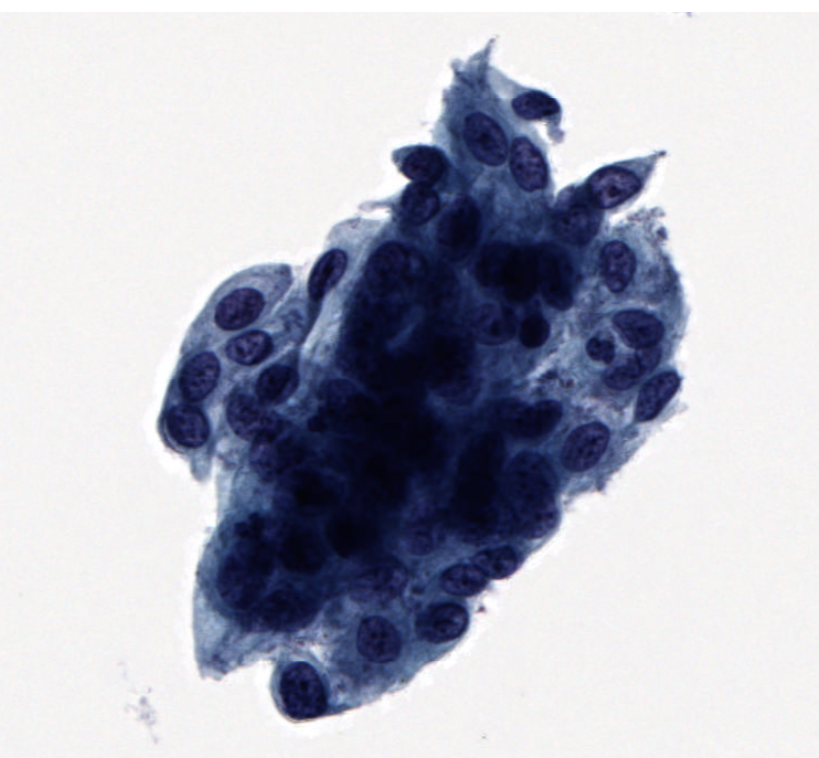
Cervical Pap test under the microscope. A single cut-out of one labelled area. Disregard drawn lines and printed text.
The finding here is ASC-H.